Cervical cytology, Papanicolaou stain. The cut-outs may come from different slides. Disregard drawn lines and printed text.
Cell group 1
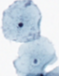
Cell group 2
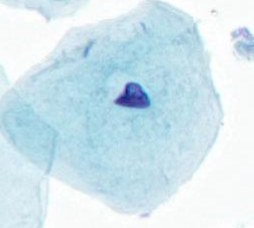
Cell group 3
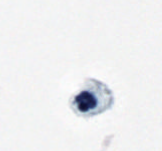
Cell group 1: intermediate squamous cell(s)
Cell group 2: intermediate squamous cell(s)
Cell group 3: neutrophil(s)